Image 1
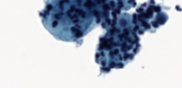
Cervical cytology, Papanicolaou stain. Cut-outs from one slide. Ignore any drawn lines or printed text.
Interpretation: polymorphonuclear neutrophil(s).
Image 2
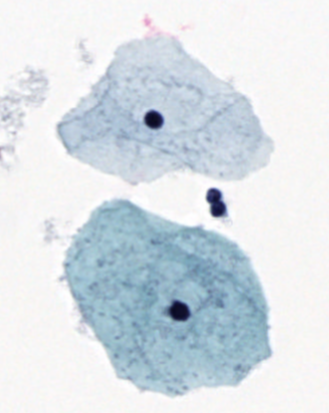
The finding here is superficial squamous cell(s).
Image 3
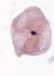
Read as superficial squamous cell(s).
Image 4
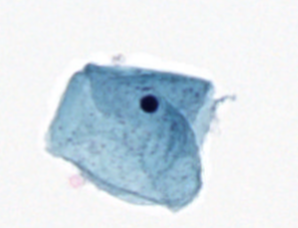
Seen here: superficial squamous cell(s) (category: normal cellular component).
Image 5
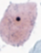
Superficial squamous cell(s).
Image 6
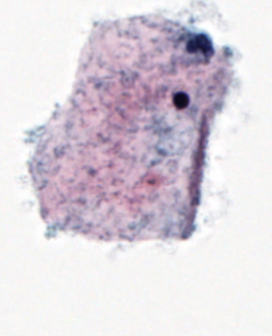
The finding here is superficial squamous cell(s).
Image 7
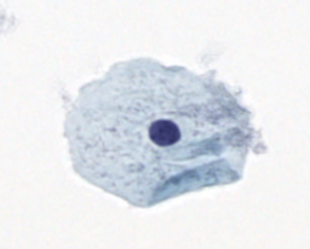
Intermediate squamous cell(s). Category: normal cellular component.
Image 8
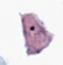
Read as superficial squamous cell(s).